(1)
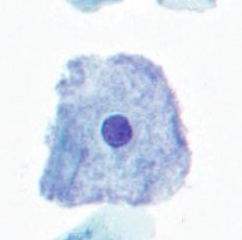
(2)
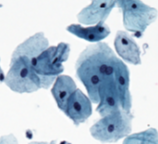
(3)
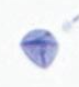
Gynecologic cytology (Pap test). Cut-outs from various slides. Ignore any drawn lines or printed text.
{"image_1": "Gardnerella vaginalis", "image_2": "intermediate squamous cell(s)", "image_3": "lymphocyte(s)"}